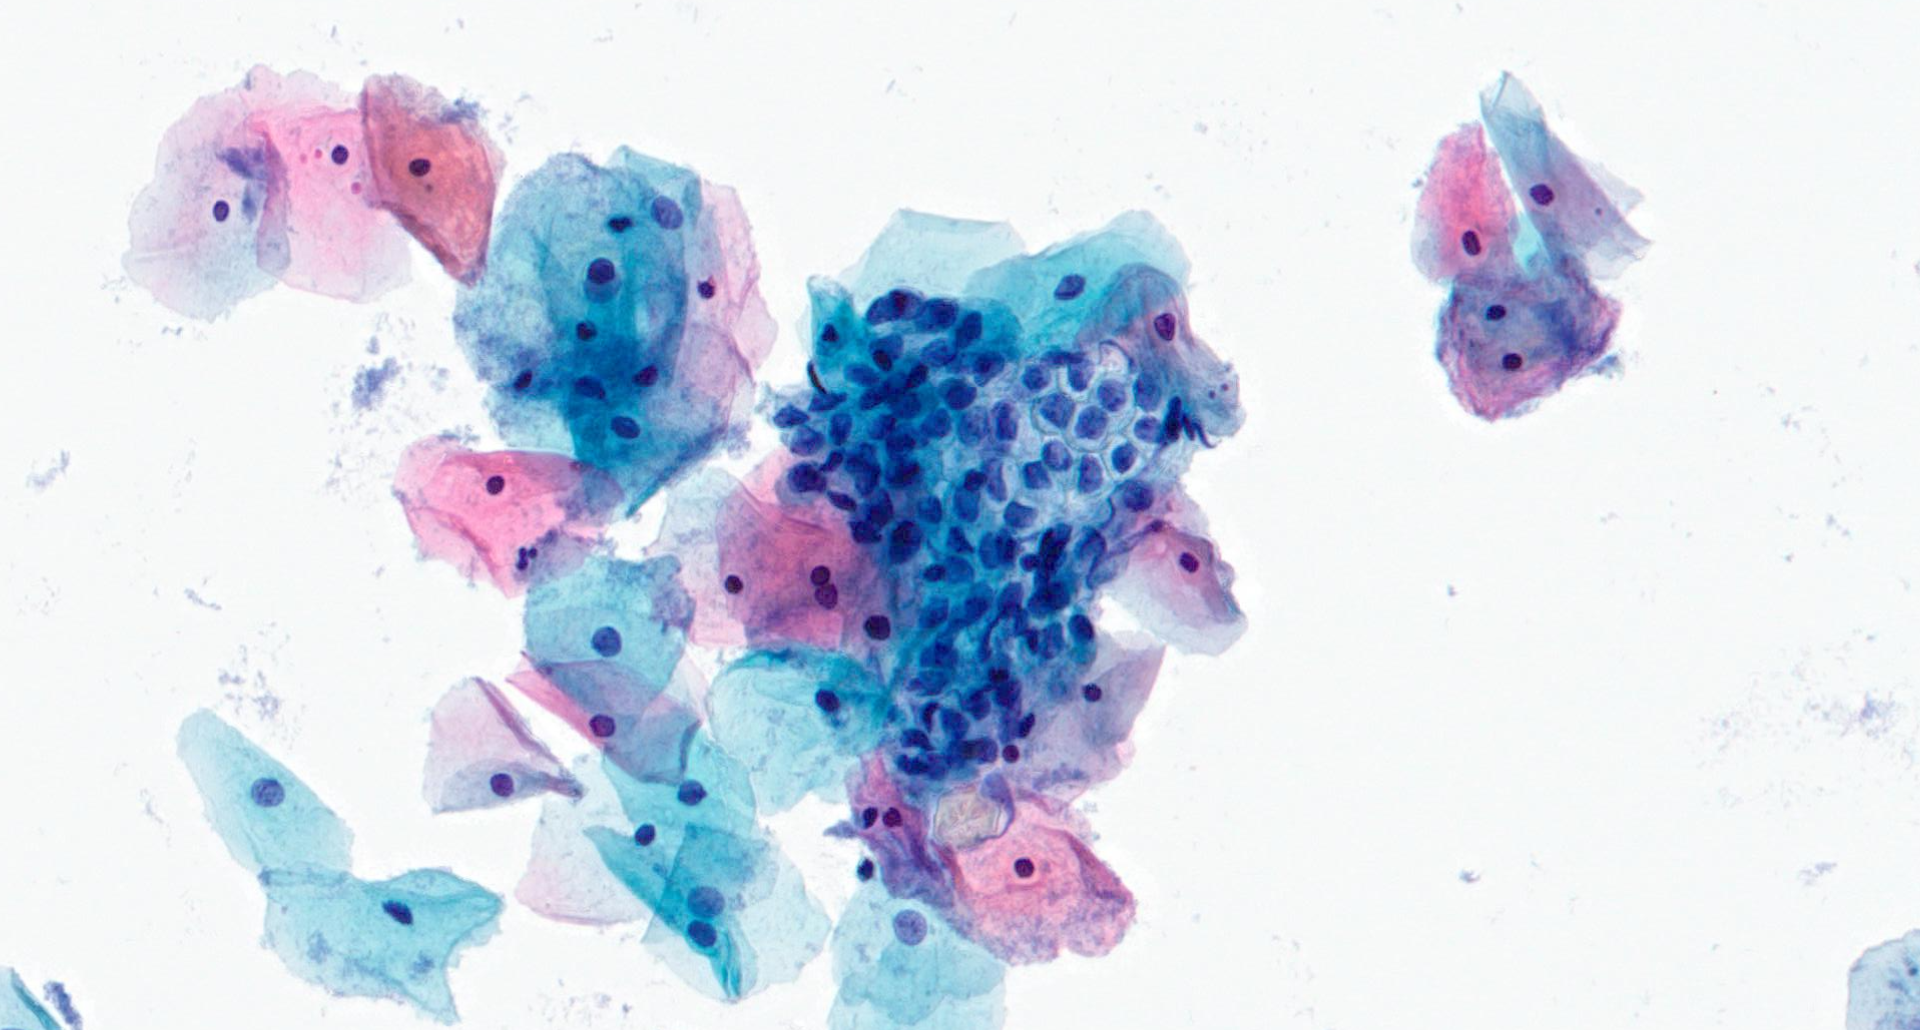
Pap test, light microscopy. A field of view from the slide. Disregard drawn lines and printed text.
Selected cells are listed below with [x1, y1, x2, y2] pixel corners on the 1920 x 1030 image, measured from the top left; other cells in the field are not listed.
- [77, 31, 519, 311]: superficial squamous cell(s)
- [153, 699, 503, 1030]: intermediate squamous cell(s)
- [503, 525, 726, 796]: intermediate squamous cell(s)
- [749, 266, 1205, 796]: endocervical cell(s)
- [1374, 38, 1633, 433]: superficial squamous cell(s)